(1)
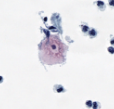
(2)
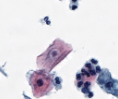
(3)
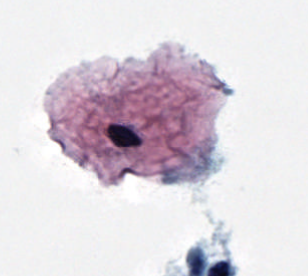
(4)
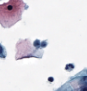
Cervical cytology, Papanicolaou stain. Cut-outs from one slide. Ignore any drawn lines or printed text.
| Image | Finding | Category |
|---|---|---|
| 1 | squamous cell(s) with a perinuclear halo | - |
| 2 | squamous cell(s) with a perinuclear halo | - |
| 3 | superficial squamous cell(s) | normal cellular component |
| 4 | Trichomonas vaginalis | organism |